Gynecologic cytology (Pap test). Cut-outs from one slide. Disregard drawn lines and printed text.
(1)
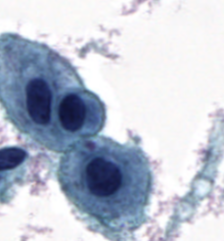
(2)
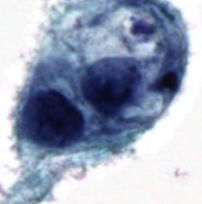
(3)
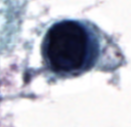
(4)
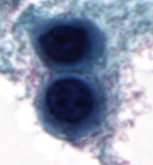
{"image_1": "parabasal cell(s)", "image_2": "adenocarcinoma, NOS", "image_3": "adenocarcinoma, NOS", "image_4": "adenocarcinoma, NOS"}